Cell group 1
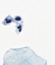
Papanicolaou-stained cervical cytology.
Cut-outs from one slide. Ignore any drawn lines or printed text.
Finding: polymorphonuclear neutrophil(s)
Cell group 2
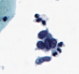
Finding: polymorphonuclear neutrophil(s)
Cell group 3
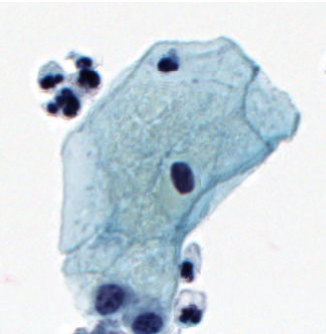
Finding: superficial squamous cell(s)
Category: normal cellular component